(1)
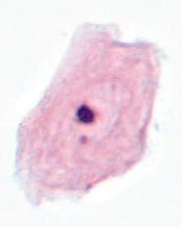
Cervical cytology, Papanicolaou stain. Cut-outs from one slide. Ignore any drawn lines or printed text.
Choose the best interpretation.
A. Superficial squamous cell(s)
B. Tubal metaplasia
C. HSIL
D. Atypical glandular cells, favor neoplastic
A. Superficial squamous cell(s)
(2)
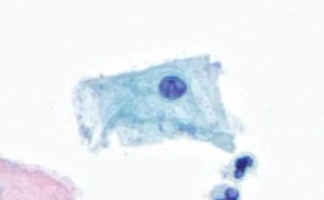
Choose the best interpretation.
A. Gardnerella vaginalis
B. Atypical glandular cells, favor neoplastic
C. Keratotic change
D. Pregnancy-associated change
A. Gardnerella vaginalis